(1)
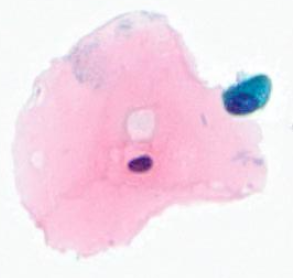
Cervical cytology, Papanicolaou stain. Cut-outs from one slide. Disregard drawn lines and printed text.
Interpretation: superficial squamous cell(s).
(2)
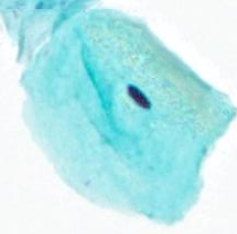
Interpretation: superficial squamous cell(s).
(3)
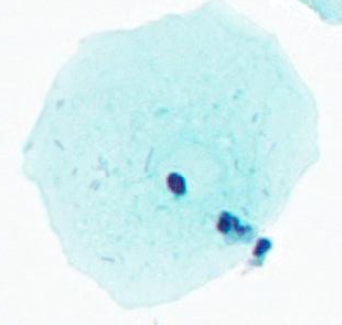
Read as superficial squamous cell(s).
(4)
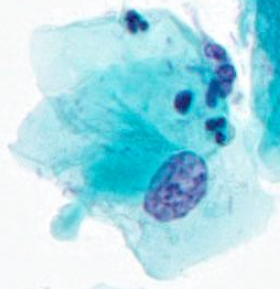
Read as low-grade squamous intraepithelial lesion (LSIL).
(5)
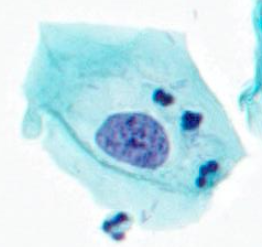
Seen here: low-grade squamous intraepithelial lesion (LSIL) (category: epithelial cell abnormality, squamous).
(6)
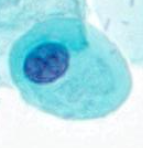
This shows atypical squamous cells, cannot exclude HSIL (ASC-H).